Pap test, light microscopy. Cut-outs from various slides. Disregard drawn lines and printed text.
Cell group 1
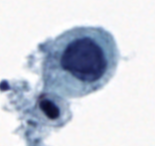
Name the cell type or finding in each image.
Squamous metaplasia.
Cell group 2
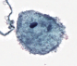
Shift in flora suggestive of bacterial vaginosis.
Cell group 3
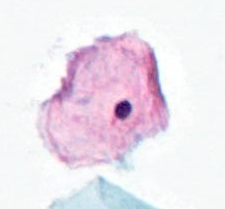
The finding here is superficial squamous cell(s).
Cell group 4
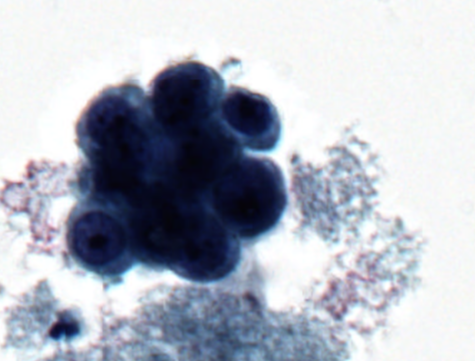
This shows endometrial cells.